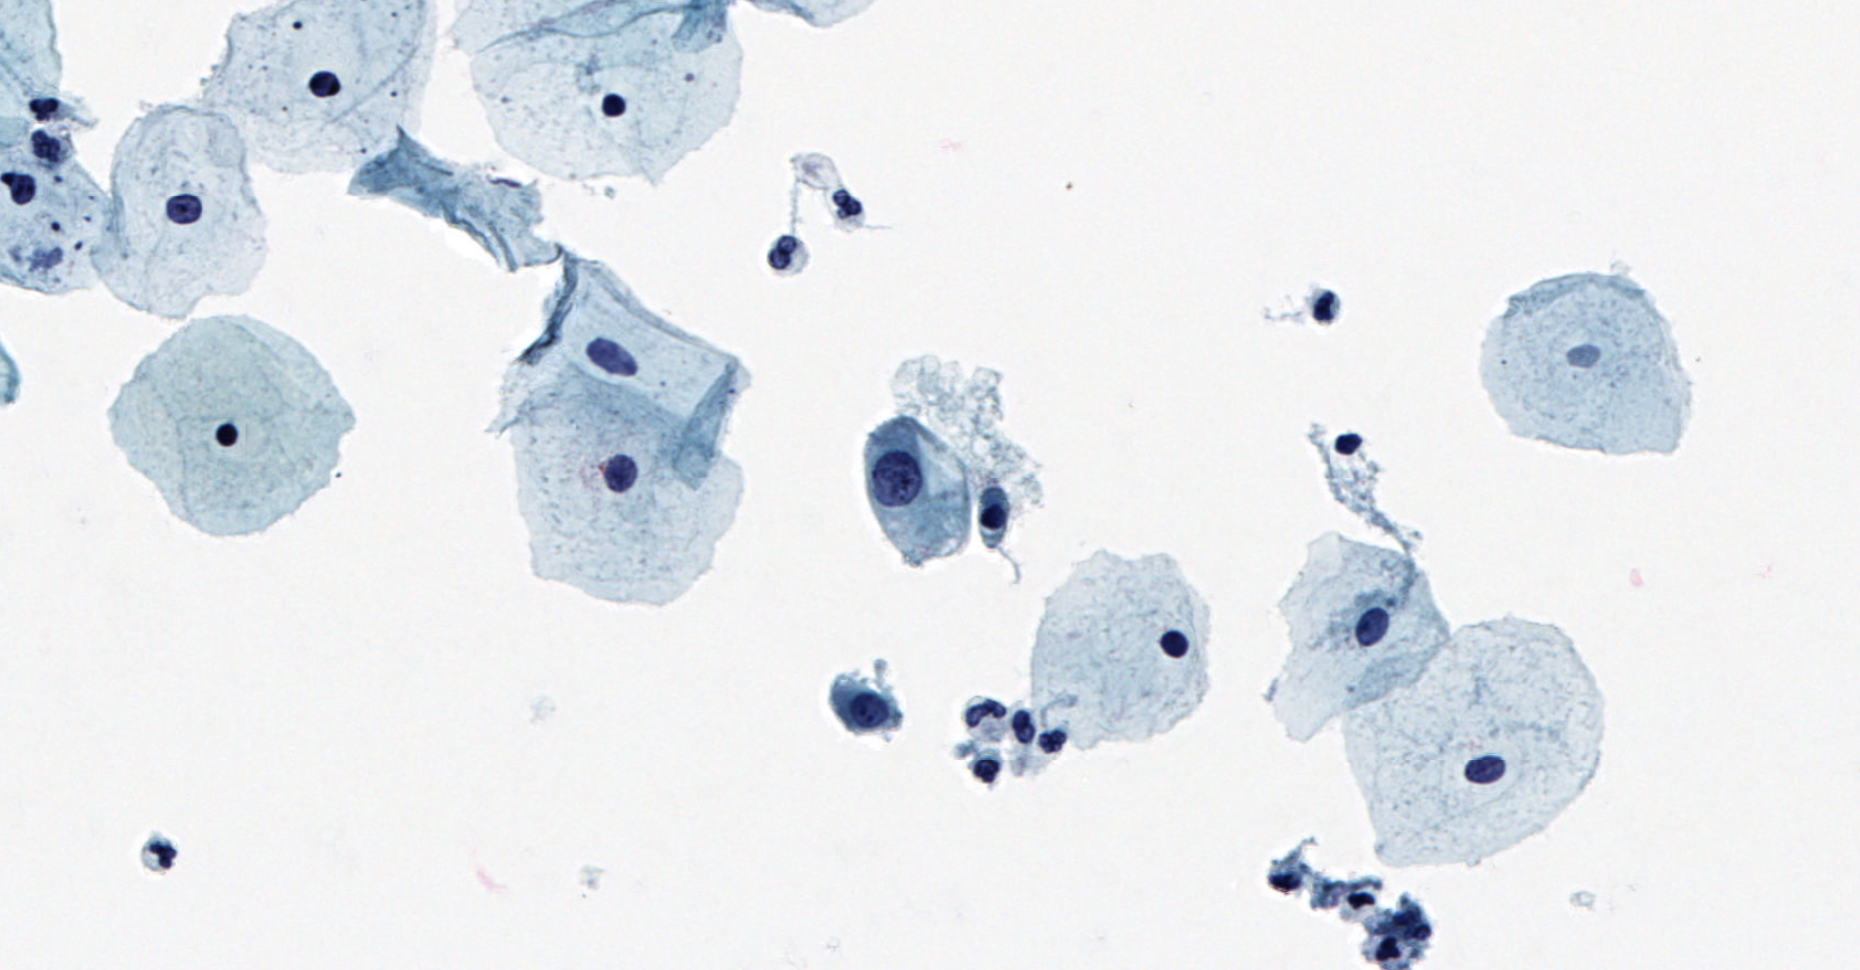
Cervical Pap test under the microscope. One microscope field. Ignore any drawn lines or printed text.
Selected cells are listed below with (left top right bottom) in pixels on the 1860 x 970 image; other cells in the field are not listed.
- (85 10 516 305): intermediate squamous cell(s)
- (111 313 389 576): superficial squamous cell(s)
- (120 823 236 906): neutrophil(s)
- (516 265 795 648): intermediate squamous cell(s)
- (535 14 857 213): superficial squamous cell(s)
- (847 391 1033 613): parabasal cell(s)
- (1289 547 1672 890): intermediate squamous cell(s)
- (1294 265 1394 353): neutrophil(s)
- (1480 254 1751 486): superficial squamous cell(s)